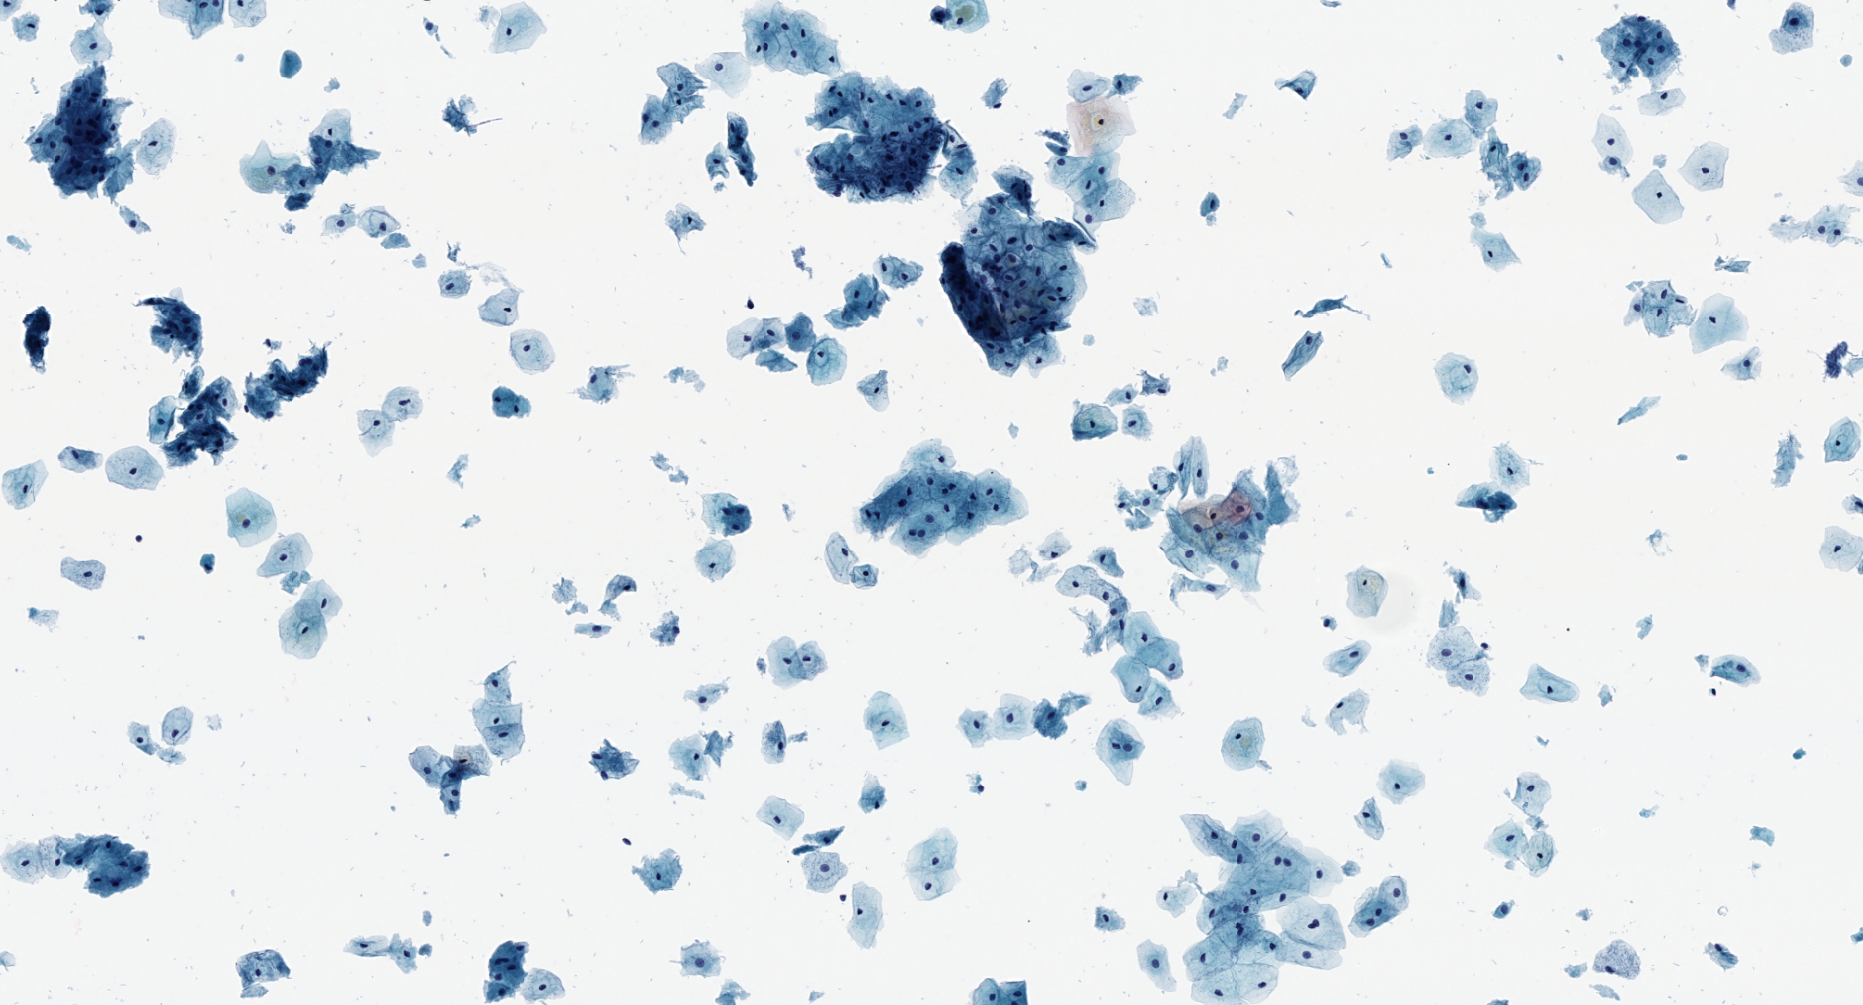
Gynecologic cytology (Pap test).
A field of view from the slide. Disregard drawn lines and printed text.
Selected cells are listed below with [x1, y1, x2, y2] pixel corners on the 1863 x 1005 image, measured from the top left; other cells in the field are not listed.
Fungal organisms morphologically consistent with Candida spp. at [433, 83, 512, 138]
Superficial squamous cell(s) at [755, 603, 837, 695]
Fungal organisms morphologically consistent with Candida spp. at [805, 78, 979, 210]